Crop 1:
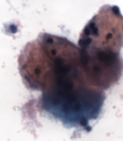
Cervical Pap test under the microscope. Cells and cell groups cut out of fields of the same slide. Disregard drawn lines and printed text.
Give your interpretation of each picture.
This shows Gardnerella vaginalis (shift in flora suggestive of bacterial vaginosis).
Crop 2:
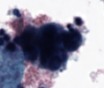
HSV-infected cell(s). Category: organism.